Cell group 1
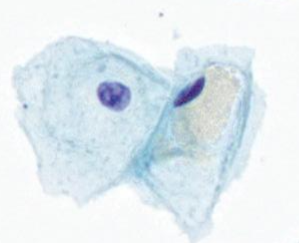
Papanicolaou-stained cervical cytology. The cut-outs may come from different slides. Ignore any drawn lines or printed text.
Intermediate squamous cell(s). Category: normal cellular component.
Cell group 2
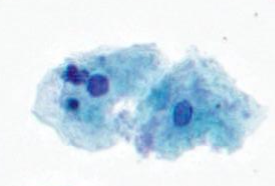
Read as Gardnerella vaginalis.
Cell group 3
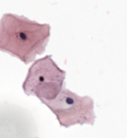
Interpretation: superficial squamous cell(s).
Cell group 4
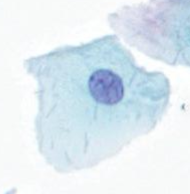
Interpretation: intermediate squamous cell(s).